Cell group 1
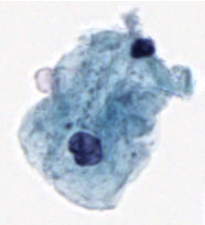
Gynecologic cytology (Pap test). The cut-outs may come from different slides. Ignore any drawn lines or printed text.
Seen here: intermediate squamous cell(s) (category: normal cellular component).
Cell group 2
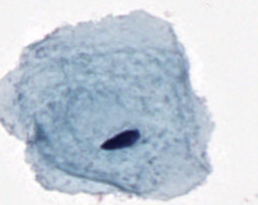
Interpretation: intermediate squamous cell(s).
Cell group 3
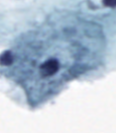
Squamous cell(s) with a perinuclear halo.
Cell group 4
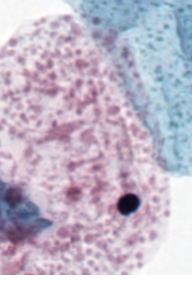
This shows superficial squamous cell(s).
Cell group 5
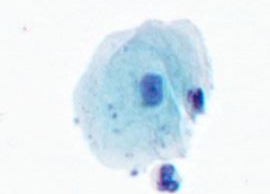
The finding here is intermediate squamous cell(s).
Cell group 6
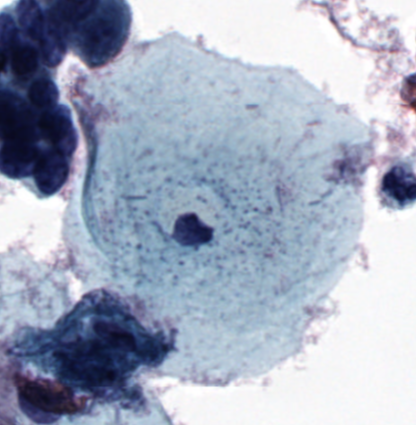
The finding here is intermediate squamous cell(s).
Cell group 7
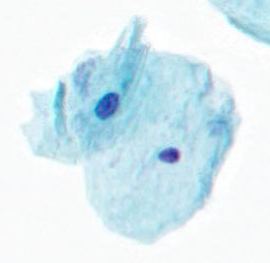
The finding here is intermediate squamous cell(s).
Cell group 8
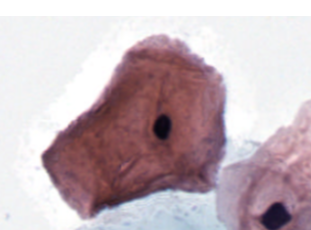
Interpretation: superficial squamous cell(s).